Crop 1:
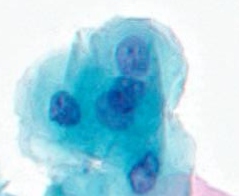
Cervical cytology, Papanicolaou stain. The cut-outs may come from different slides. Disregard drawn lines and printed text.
Squamous metaplasia. Category: non-neoplastic finding.
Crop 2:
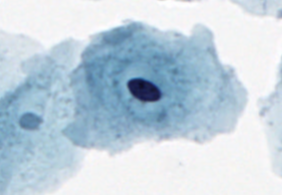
Read as intermediate squamous cell(s).
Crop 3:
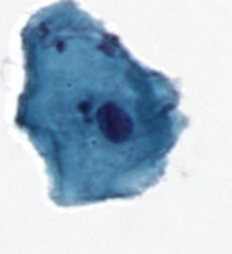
Intermediate squamous cell(s). Category: normal cellular component.